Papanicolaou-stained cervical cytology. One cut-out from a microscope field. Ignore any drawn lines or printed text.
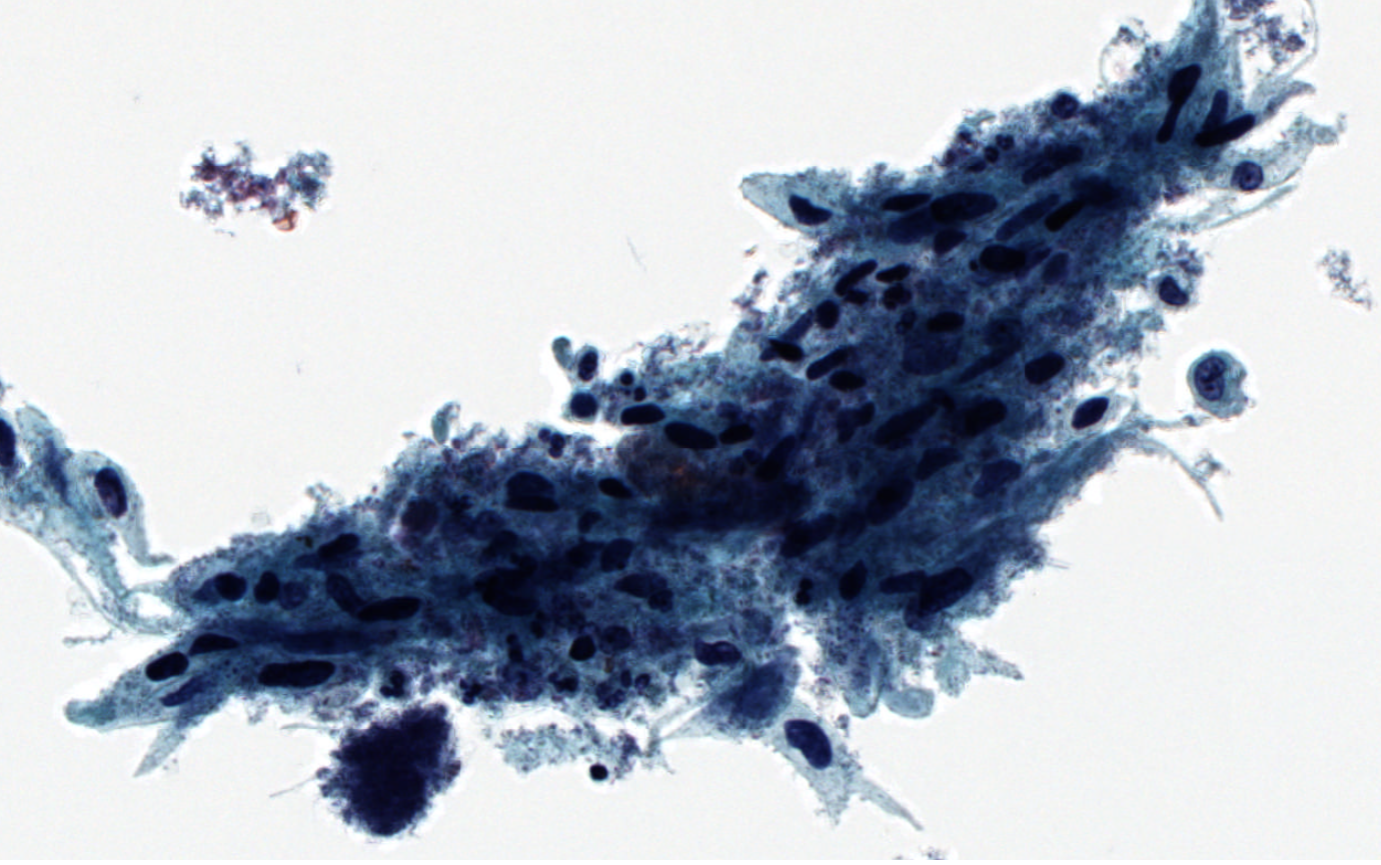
Read as squamous cell carcinoma (SCC).